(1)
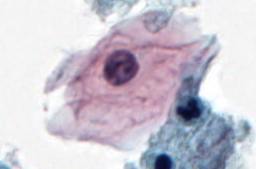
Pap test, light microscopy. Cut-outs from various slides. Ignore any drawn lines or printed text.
This shows superficial squamous cell(s).
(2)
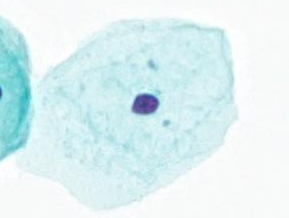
Interpretation: superficial squamous cell(s).
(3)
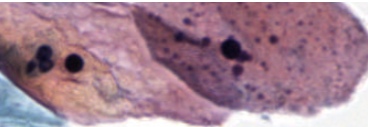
The finding here is superficial squamous cell(s).
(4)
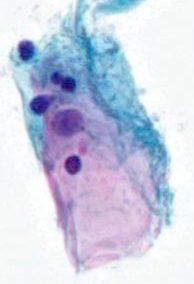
This shows superficial squamous cell(s).
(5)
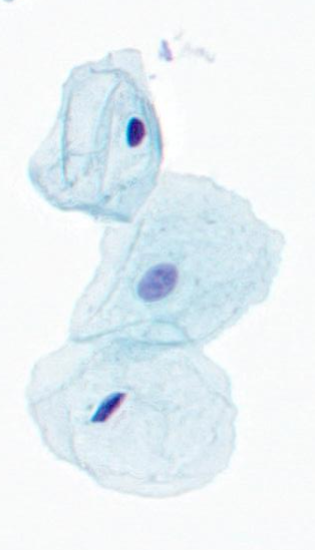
Seen here: superficial squamous cell(s) (category: normal cellular component).
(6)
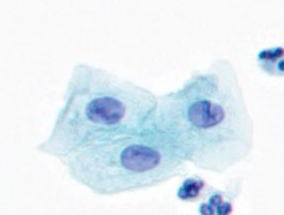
Seen here: intermediate squamous cell(s) (category: normal cellular component).
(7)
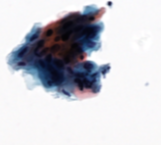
Seen here: LSIL (category: epithelial cell abnormality, squamous).
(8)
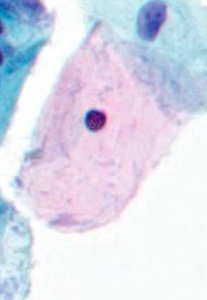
Seen here: superficial squamous cell(s) (category: normal cellular component).